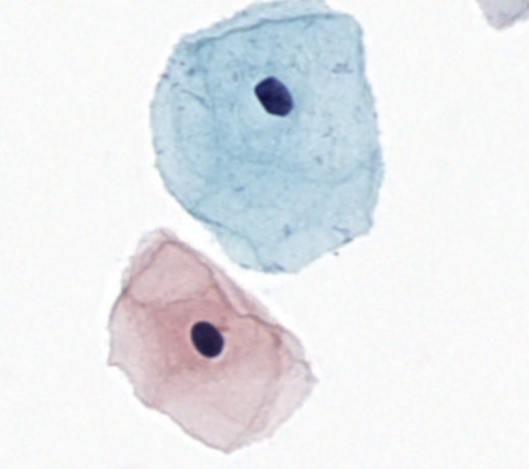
Cervical Pap test under the microscope.
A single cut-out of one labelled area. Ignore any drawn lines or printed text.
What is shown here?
Seen here: superficial squamous cell(s) (category: normal cellular component).